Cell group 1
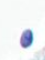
Pap test, light microscopy.
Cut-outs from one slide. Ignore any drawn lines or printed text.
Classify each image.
Read as lymphocyte(s).
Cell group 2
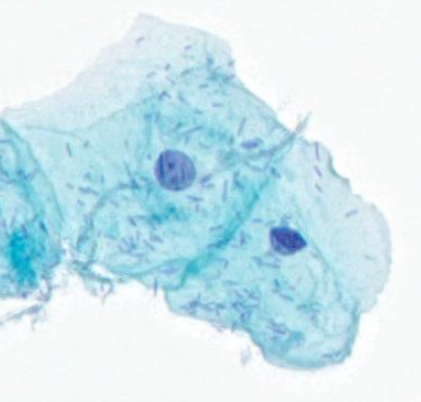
Read as intermediate squamous cell(s).
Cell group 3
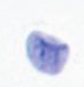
The finding here is lymphocyte(s).
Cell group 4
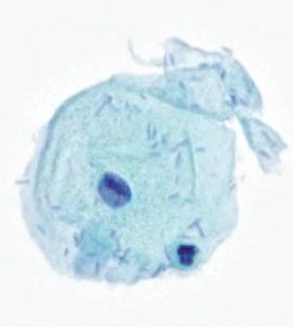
The finding here is intermediate squamous cell(s).
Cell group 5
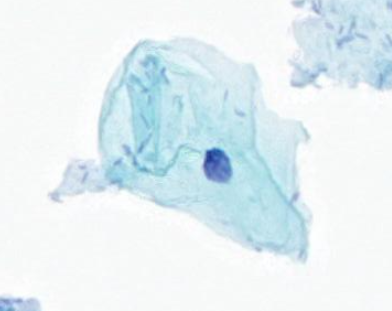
Interpretation: intermediate squamous cell(s).